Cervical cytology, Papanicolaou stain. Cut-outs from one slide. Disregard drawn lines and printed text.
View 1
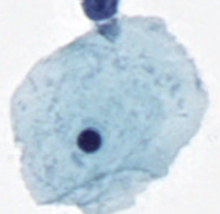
Interpretation: superficial squamous cell(s).
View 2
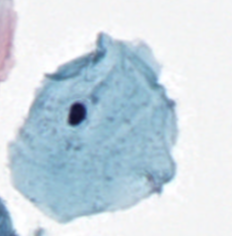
Seen here: superficial squamous cell(s) (category: normal cellular component).
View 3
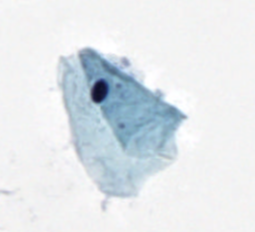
This shows superficial squamous cell(s).